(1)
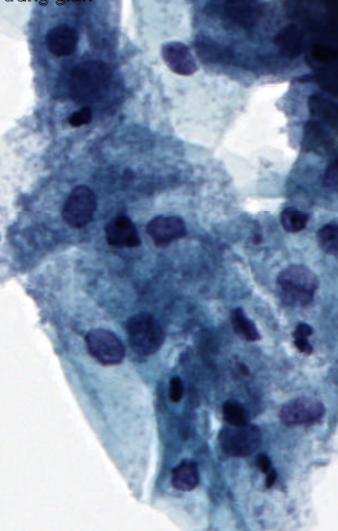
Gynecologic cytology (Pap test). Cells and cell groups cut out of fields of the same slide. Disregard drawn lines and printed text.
Candida spp. Category: organism.
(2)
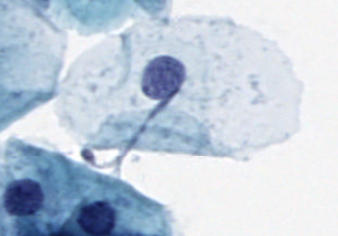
The finding here is Candida spp.
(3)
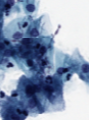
Seen here: Candida spp. (category: organism).
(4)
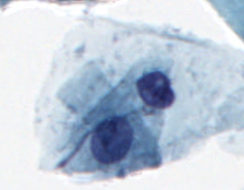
Seen here: Candida spp. (category: organism).
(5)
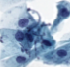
Read as Candida spp.
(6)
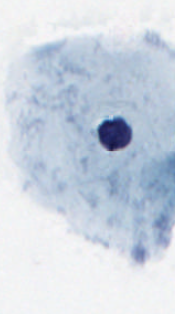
Superficial squamous cell(s).
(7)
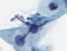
Interpretation: Candida spp.
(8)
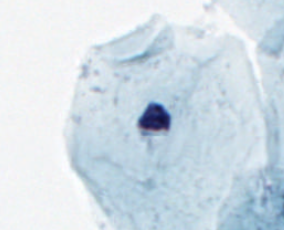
Superficial squamous cell(s).